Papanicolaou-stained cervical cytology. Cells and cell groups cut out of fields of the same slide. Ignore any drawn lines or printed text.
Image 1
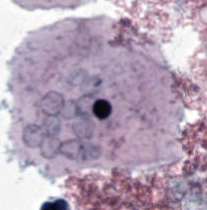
Read as superficial squamous cell(s).
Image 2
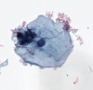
This shows intermediate squamous cell(s).
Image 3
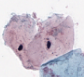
Superficial squamous cell(s). Category: normal cellular component.
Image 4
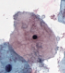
This shows superficial squamous cell(s).
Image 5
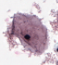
Seen here: superficial squamous cell(s) (category: normal cellular component).
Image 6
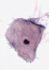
The finding here is superficial squamous cell(s).